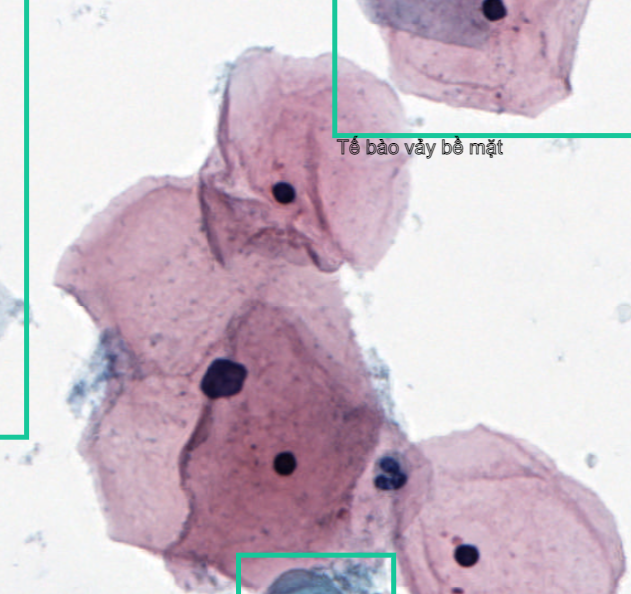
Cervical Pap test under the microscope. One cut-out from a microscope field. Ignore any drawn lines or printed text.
{"finding": "superficial squamous cell(s)", "category": "normal cellular component"}